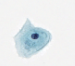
Cervical Pap test under the microscope.
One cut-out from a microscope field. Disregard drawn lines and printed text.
Finding: intermediate squamous cell(s)
Category: normal cellular component